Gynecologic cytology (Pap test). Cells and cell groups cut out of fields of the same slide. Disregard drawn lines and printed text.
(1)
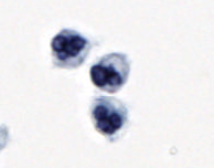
Interpretation: polymorphonuclear neutrophil(s).
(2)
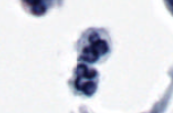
Read as polymorphonuclear neutrophil(s).